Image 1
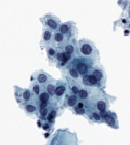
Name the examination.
Cervical cytology, Papanicolaou stain.
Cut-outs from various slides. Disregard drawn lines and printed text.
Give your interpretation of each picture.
Endocervical cell(s).
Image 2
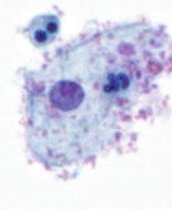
Seen here: intermediate squamous cell(s) (category: normal cellular component).
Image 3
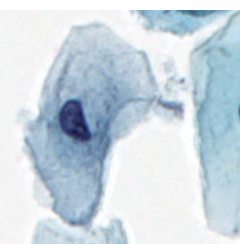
Intermediate squamous cell(s). Category: normal cellular component.
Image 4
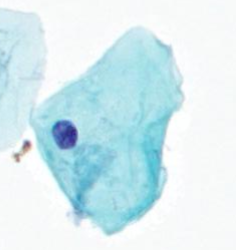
Read as intermediate squamous cell(s).
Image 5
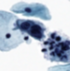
Interpretation: LSIL.